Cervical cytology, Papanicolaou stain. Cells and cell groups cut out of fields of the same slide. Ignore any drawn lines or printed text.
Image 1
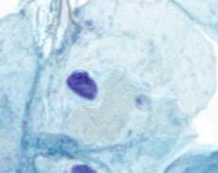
Finding: superficial squamous cell(s)
Category: normal cellular component
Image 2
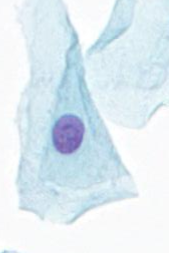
Finding: intermediate squamous cell(s)
Category: normal cellular component